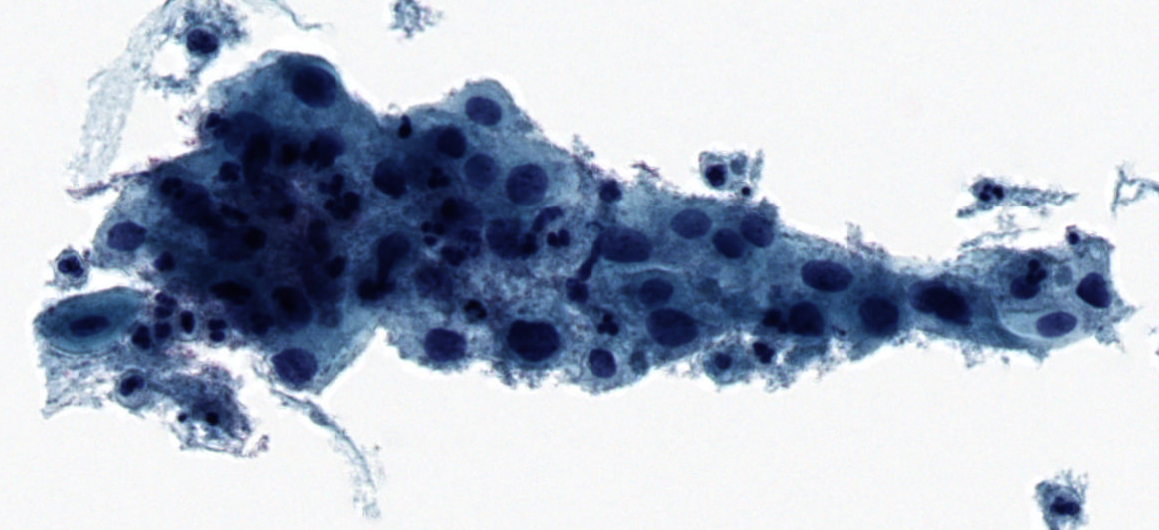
Gynecologic cytology (Pap test).
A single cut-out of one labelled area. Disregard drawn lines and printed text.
{"finding": "parabasal cell(s)", "category": "normal cellular component"}